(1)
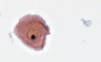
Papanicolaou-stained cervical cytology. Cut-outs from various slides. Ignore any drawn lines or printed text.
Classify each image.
This shows superficial squamous cell(s).
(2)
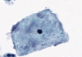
The finding here is Gardnerella vaginalis.
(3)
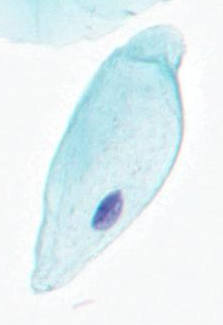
Intermediate squamous cell(s). Category: normal cellular component.
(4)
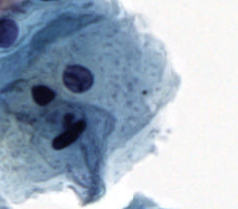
This shows intermediate squamous cell(s).
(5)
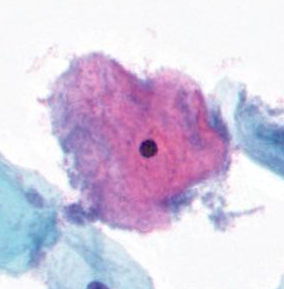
Seen here: Gardnerella vaginalis (category: organism).